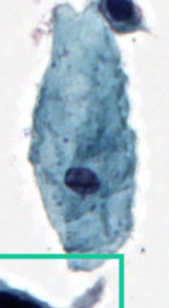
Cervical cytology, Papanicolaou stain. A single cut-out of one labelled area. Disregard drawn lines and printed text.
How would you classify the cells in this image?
Intermediate squamous cell(s).